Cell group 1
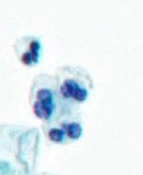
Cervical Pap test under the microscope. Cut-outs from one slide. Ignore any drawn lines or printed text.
Read as polymorphonuclear neutrophil(s).
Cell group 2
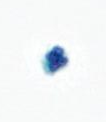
Polymorphonuclear neutrophil(s).
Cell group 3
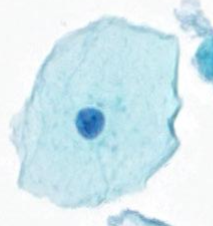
Intermediate squamous cell(s).